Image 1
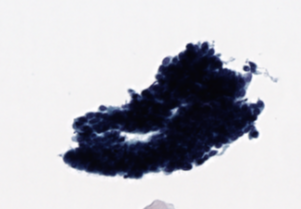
Gynecologic cytology (Pap test).
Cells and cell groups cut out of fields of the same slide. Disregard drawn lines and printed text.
Finding: endocervical glandular cell(s)
Category: normal cellular component
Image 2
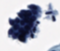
Finding: endocervical glandular cell(s)
Category: normal cellular component
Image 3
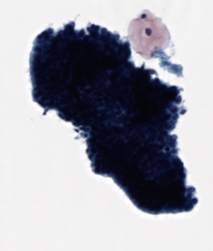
Finding: endocervical glandular cell(s)
Category: normal cellular component